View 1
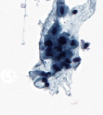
Papanicolaou-stained cervical cytology.
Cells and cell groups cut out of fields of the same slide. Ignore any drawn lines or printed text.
ASC-US. Category: epithelial cell abnormality, squamous.
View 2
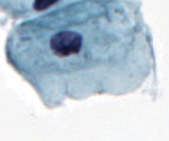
The finding here is intermediate squamous cell(s).
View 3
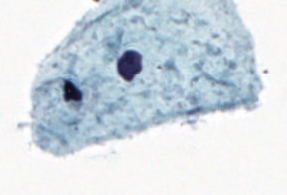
Intermediate squamous cell(s).
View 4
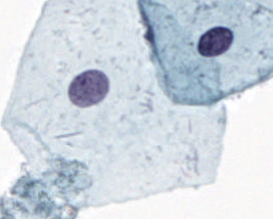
Seen here: intermediate squamous cell(s) (category: normal cellular component).
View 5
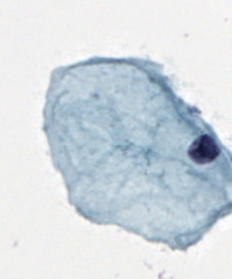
Interpretation: superficial squamous cell(s).